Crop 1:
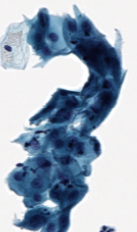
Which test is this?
Cervical cytology, Papanicolaou stain.
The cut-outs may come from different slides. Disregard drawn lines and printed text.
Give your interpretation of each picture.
Read as squamous cell(s) with repair.
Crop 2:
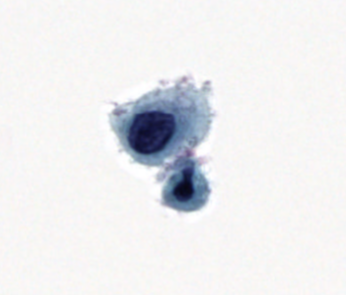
Seen here: high-grade squamous intraepithelial lesion (HSIL) (category: epithelial cell abnormality, squamous).
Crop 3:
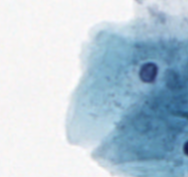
Superficial squamous cell(s).
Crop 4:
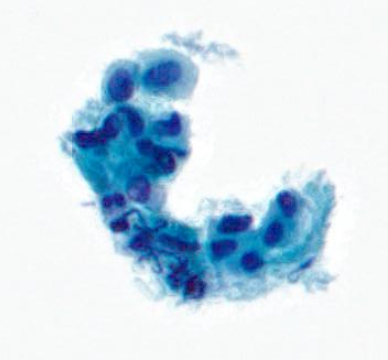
Interpretation: parabasal cell(s).